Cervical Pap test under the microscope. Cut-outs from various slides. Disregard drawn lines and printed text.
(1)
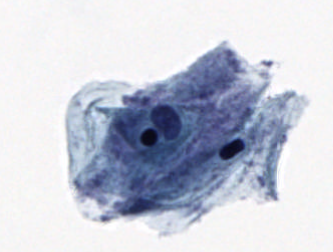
Interpretation: shift in flora suggestive of bacterial vaginosis.
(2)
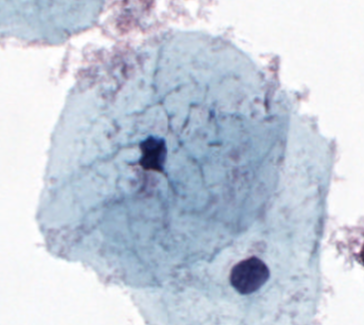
Seen here: superficial squamous cell(s) (category: normal cellular component).
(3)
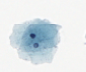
Interpretation: superficial squamous cell(s).
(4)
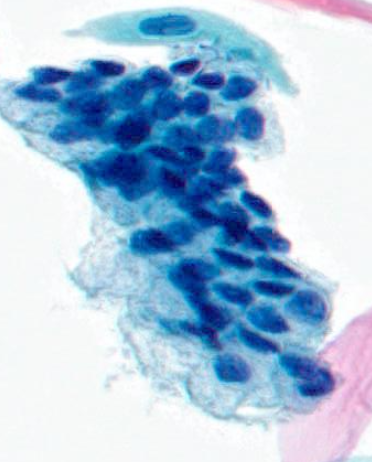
Endocervical glandular cell(s). Category: normal cellular component.
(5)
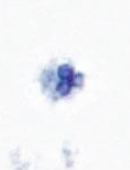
Interpretation: polymorphonuclear neutrophil(s).